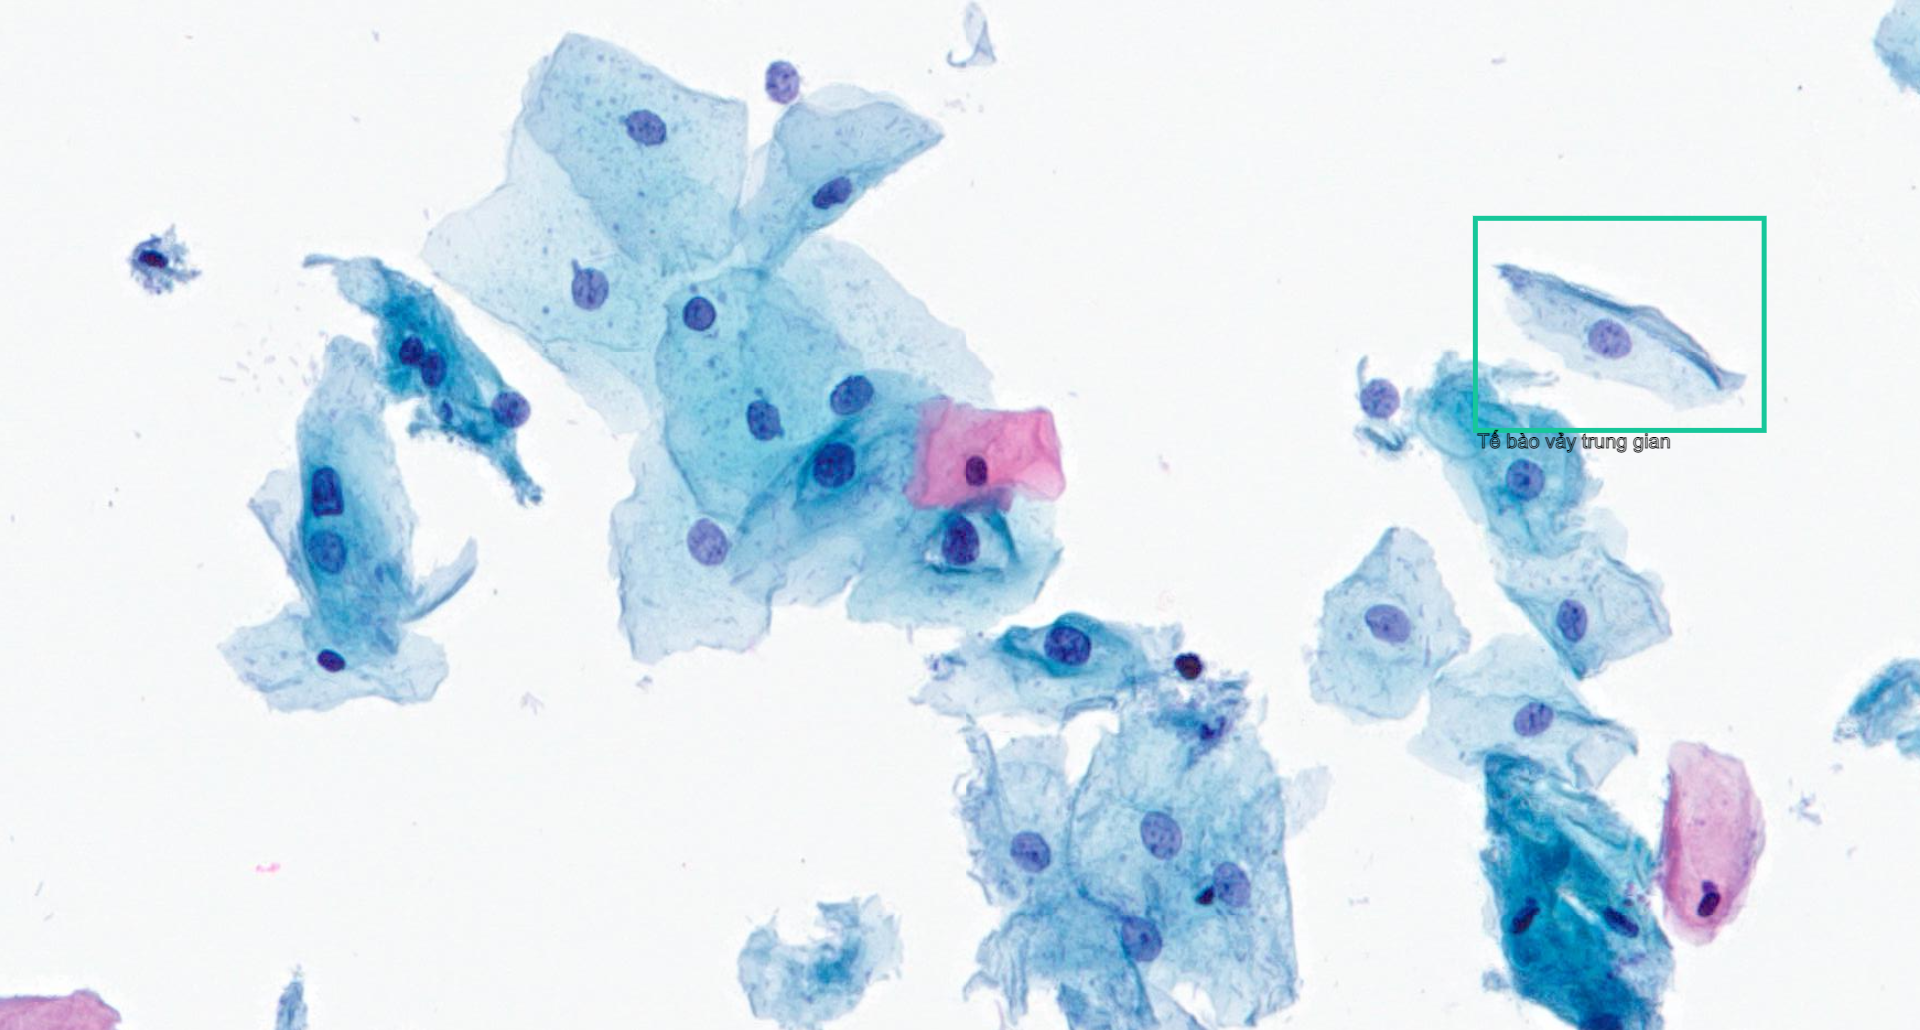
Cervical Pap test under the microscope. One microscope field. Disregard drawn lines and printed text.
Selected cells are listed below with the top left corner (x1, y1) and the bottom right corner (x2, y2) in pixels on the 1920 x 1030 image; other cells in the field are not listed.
Superficial squamous cell(s) at x1=900, y1=385, x2=1099, y2=521
Intermediate squamous cell(s) at x1=1475, y1=218, x2=1764, y2=430
Superficial squamous cell(s) at x1=1645, y1=728, x2=1791, y2=970